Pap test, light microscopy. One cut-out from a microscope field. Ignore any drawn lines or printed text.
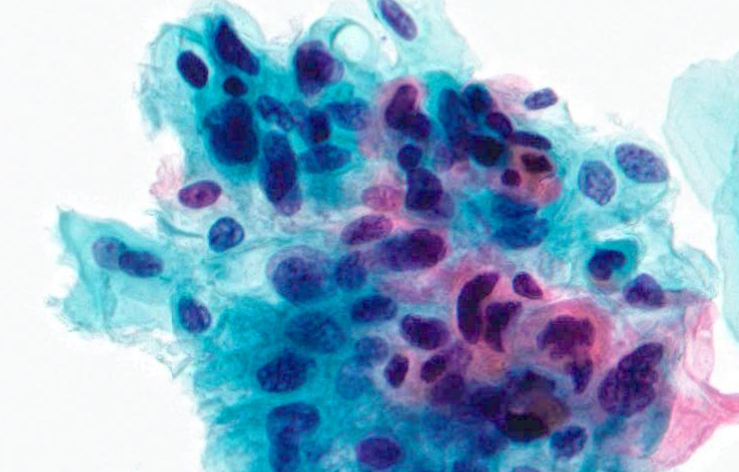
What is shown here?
Interpretation: high-grade squamous intraepithelial lesion (HSIL).